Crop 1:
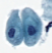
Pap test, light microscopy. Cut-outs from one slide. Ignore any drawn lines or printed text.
{"finding": "squamous metaplasia", "category": "non-neoplastic finding"}
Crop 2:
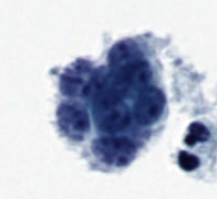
{"finding": "endocervical cells with repair", "category": "non-neoplastic finding"}
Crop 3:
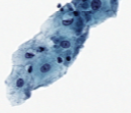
{"finding": "intermediate squamous cell(s)", "category": "normal cellular component"}